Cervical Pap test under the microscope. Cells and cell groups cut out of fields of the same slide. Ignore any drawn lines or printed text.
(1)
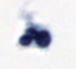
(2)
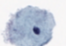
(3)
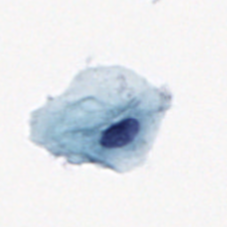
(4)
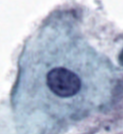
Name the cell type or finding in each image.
Image 1: neutrophil(s)
Image 2: superficial squamous cell(s)
Image 3: intermediate squamous cell(s)
Image 4: intermediate squamous cell(s)